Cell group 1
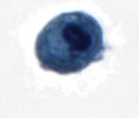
Papanicolaou-stained cervical cytology.
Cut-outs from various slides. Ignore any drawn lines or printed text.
{"finding": "parabasal cell(s)", "category": "normal cellular component"}
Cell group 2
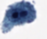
{"finding": "Gardnerella vaginalis", "category": "organism"}
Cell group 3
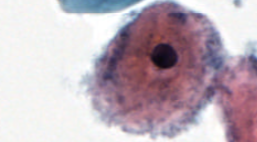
{"finding": "Gardnerella vaginalis", "category": "organism"}
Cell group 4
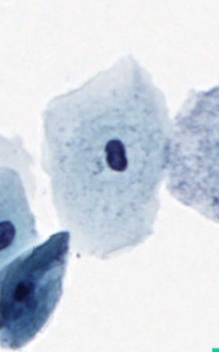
{"finding": "superficial squamous cell(s)", "category": "normal cellular component"}
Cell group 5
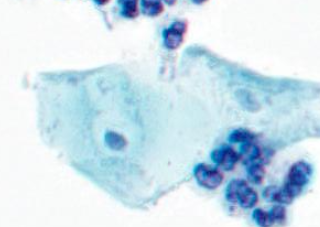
{"finding": "superficial squamous cell(s)", "category": "normal cellular component"}